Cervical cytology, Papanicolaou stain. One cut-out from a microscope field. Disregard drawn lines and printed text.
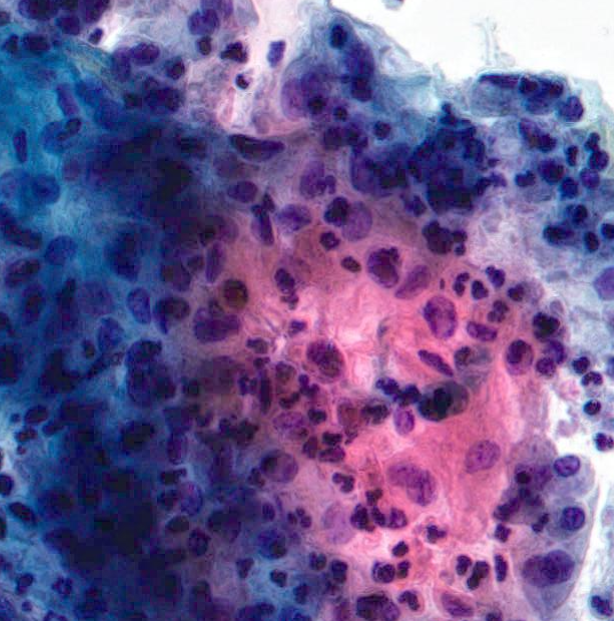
HSIL. Category: epithelial cell abnormality, squamous.